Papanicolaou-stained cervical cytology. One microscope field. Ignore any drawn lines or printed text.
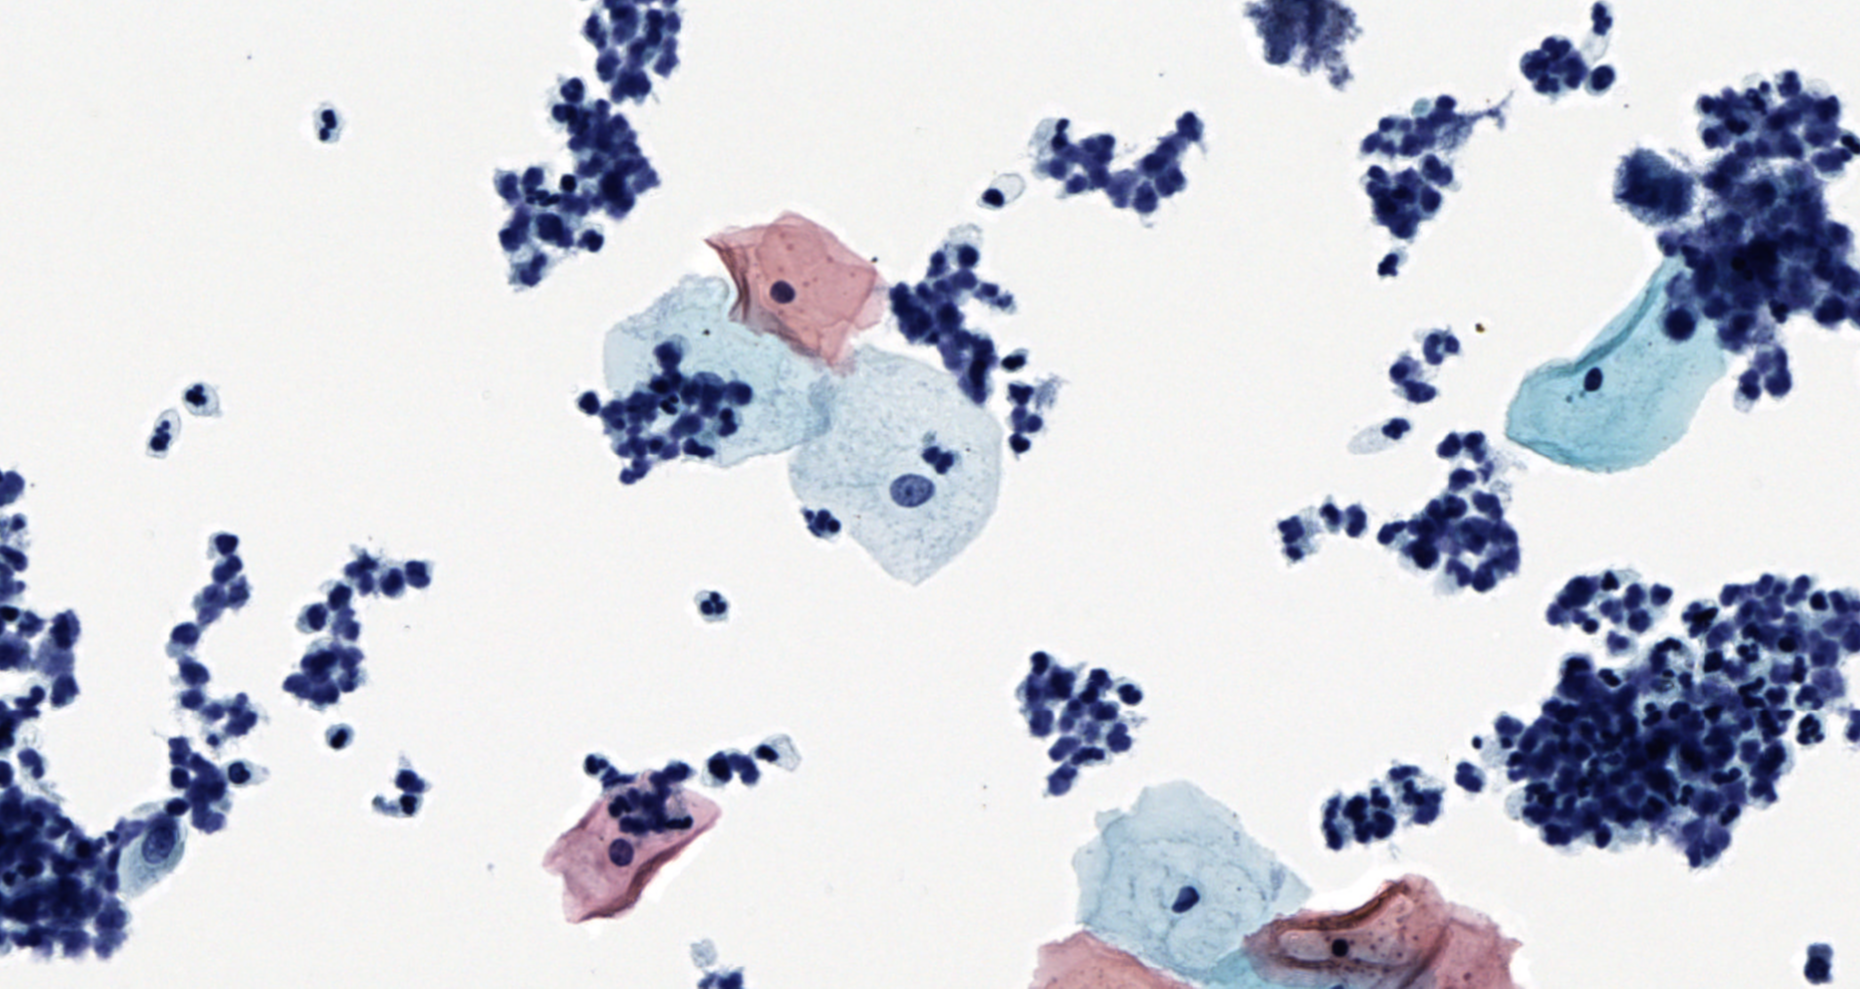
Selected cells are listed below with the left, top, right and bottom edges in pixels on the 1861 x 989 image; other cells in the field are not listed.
Intermediate squamous cell(s) at left=791, top=336, right=1102, bottom=631